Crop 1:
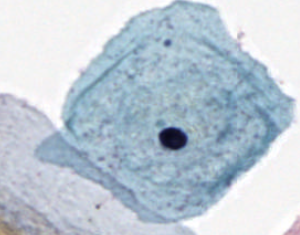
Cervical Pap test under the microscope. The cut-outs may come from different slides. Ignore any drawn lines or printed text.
The finding here is superficial squamous cell(s).
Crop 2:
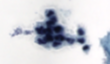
The finding here is atypical endocervical cells, favor neoplastic.
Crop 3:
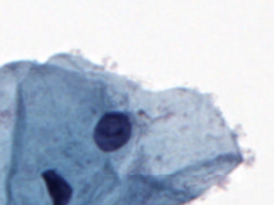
Intermediate squamous cell(s).
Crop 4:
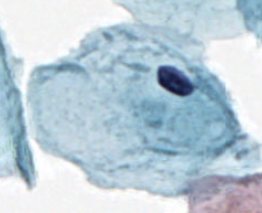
Seen here: intermediate squamous cell(s) (category: normal cellular component).
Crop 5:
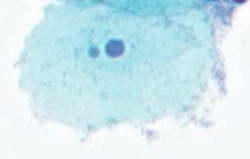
This shows superficial squamous cell(s).
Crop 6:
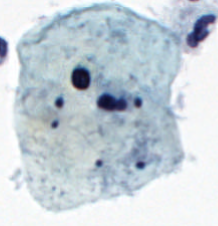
Superficial squamous cell(s). Category: normal cellular component.